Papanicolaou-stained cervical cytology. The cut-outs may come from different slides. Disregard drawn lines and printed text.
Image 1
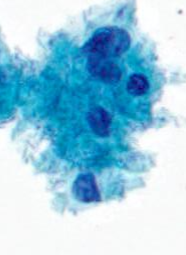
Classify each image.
Gardnerella vaginalis.
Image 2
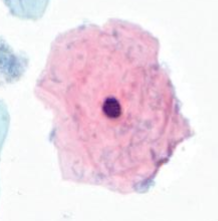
This shows superficial squamous cell(s).
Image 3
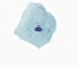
Read as intermediate squamous cell(s).
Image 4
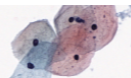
Interpretation: superficial squamous cell(s).
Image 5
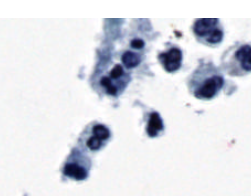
The finding here is neutrophil(s).
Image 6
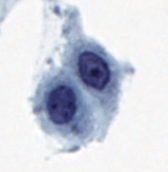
This shows squamous metaplasia.
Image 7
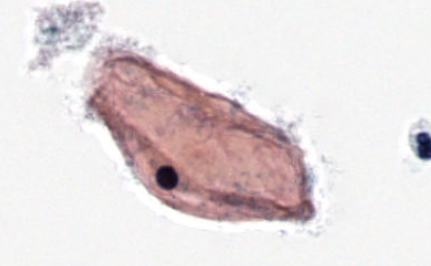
The finding here is superficial squamous cell(s).
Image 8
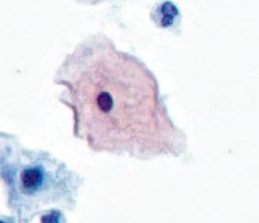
This shows superficial squamous cell(s).